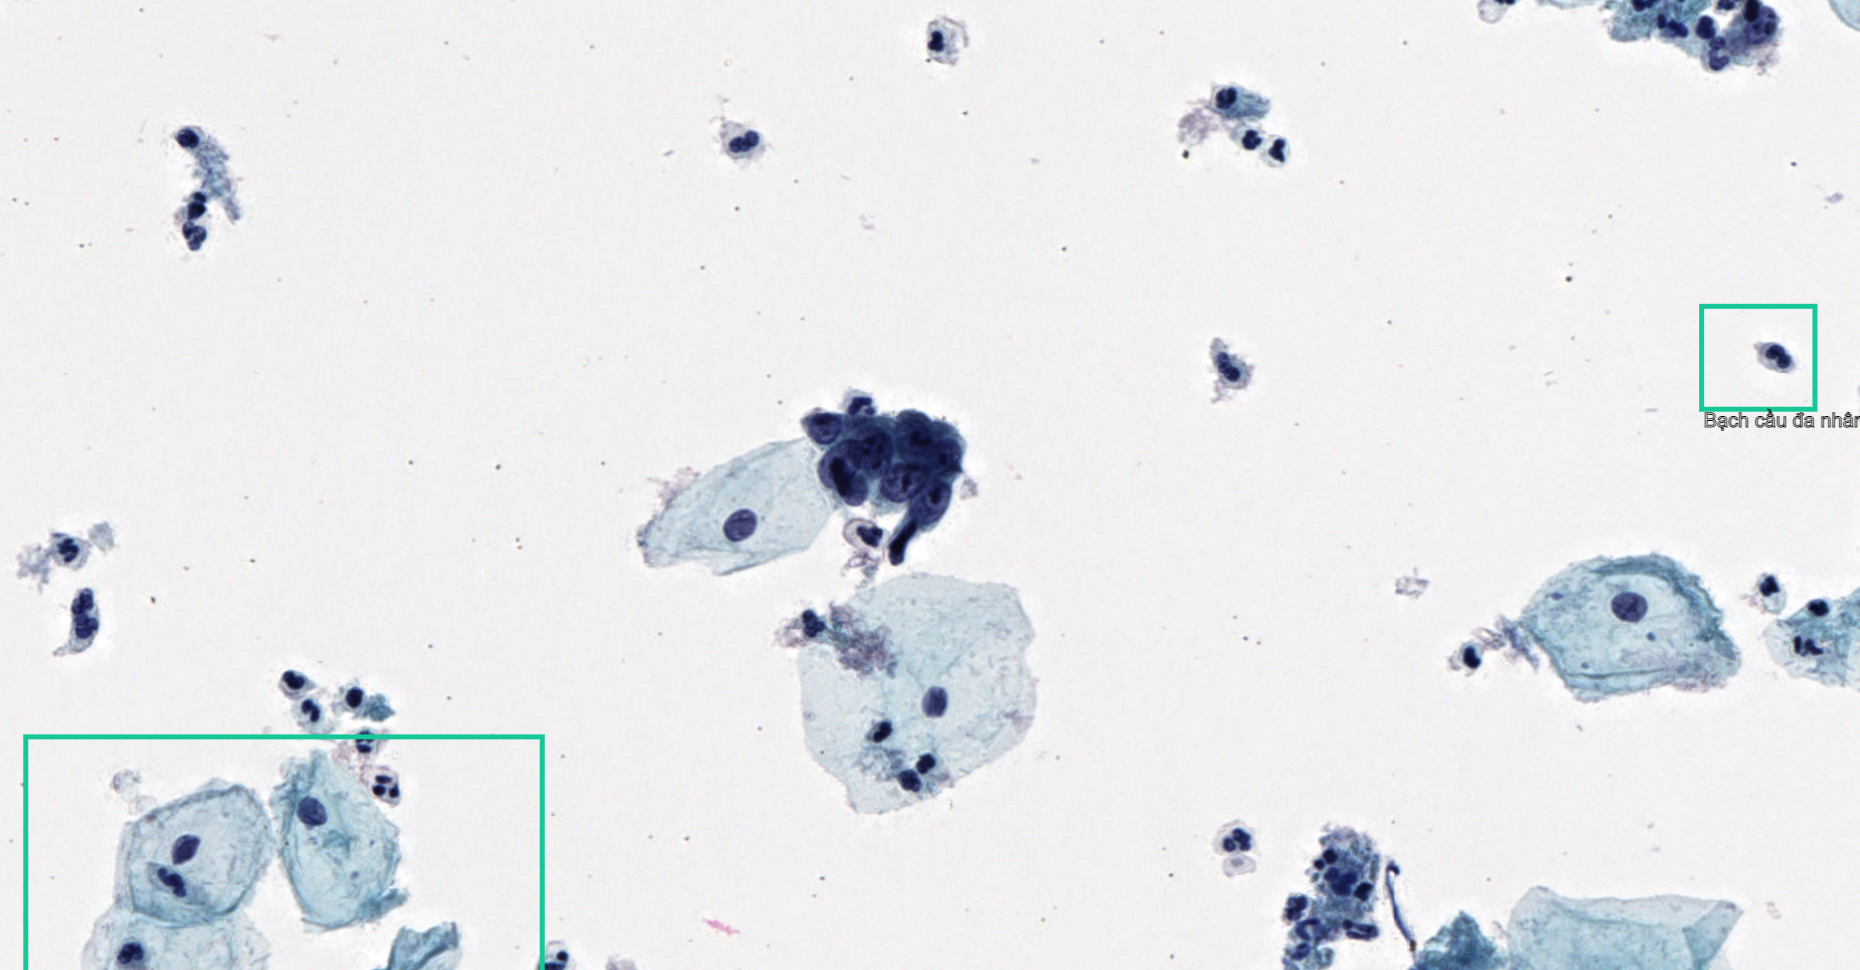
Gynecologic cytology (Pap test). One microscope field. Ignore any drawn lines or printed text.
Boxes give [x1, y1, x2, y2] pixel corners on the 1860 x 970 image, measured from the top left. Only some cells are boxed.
Intermediate squamous cell(s) at [26, 737, 542, 970]
Polymorphonuclear neutrophil(s) at [96, 118, 316, 313]
Polymorphonuclear neutrophil(s) at [684, 86, 840, 198]
Intermediate squamous cell(s) at [731, 564, 1113, 867]
Adenocarcinoma, NOS at [746, 388, 1025, 538]
Polymorphonuclear neutrophil(s) at [895, 0, 1025, 101]
Polymorphonuclear neutrophil(s) at [1187, 67, 1400, 215]
Polymorphonuclear neutrophil(s) at [1190, 334, 1299, 416]
Intermediate squamous cell(s) at [1445, 517, 1802, 751]
Polymorphonuclear neutrophil(s) at [1702, 306, 1815, 409]